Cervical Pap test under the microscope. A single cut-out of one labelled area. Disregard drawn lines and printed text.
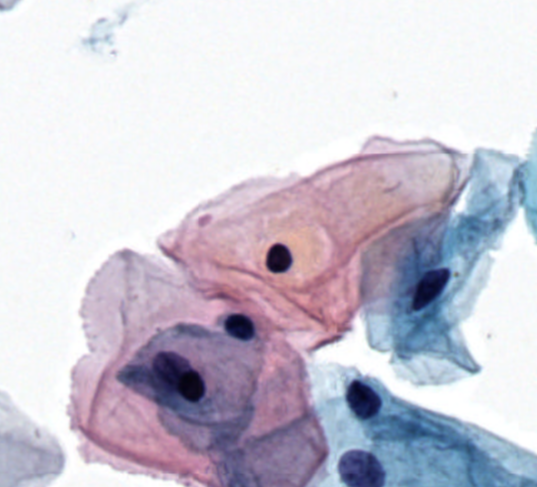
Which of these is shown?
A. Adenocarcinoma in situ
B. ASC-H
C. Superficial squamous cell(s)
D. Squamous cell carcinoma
C. Superficial squamous cell(s)